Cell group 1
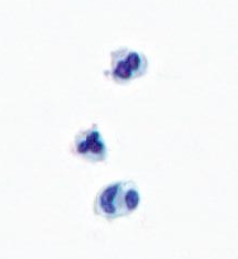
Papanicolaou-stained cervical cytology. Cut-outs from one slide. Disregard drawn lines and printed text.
This shows polymorphonuclear neutrophil(s).
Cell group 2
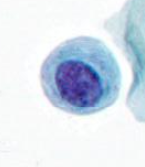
Atypical squamous cells, cannot exclude HSIL (ASC-H).
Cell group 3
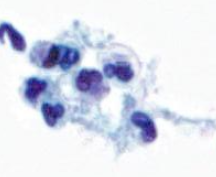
Polymorphonuclear neutrophil(s).